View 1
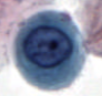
Gynecologic cytology (Pap test).
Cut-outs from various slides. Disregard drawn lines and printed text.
This shows basal cell(s).
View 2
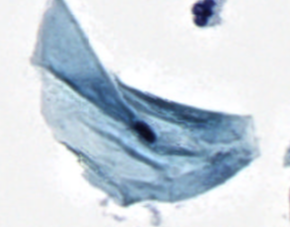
Superficial squamous cell(s). Category: normal cellular component.
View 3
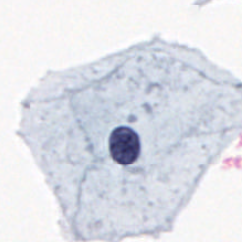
Seen here: intermediate squamous cell(s) (category: normal cellular component).